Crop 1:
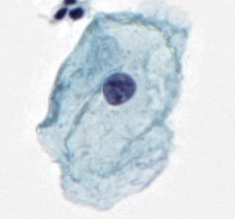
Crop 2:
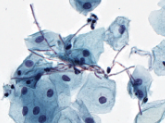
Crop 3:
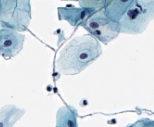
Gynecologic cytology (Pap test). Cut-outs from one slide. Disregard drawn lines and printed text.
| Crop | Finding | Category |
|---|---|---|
| 1 | intermediate squamous cell(s) | normal cellular component |
| 2 | fungal organisms morphologically consistent with Candida spp. | organism |
| 3 | fungal organisms morphologically consistent with Candida spp. | organism |